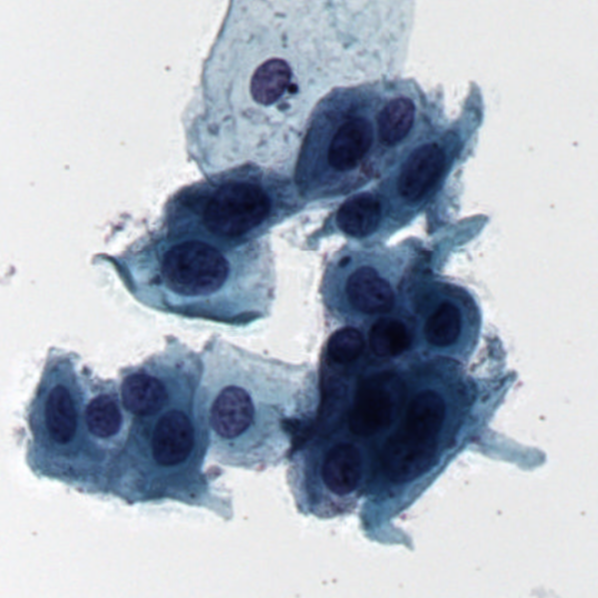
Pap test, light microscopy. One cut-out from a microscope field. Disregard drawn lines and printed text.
Finding: squamous metaplasia
Category: non-neoplastic finding